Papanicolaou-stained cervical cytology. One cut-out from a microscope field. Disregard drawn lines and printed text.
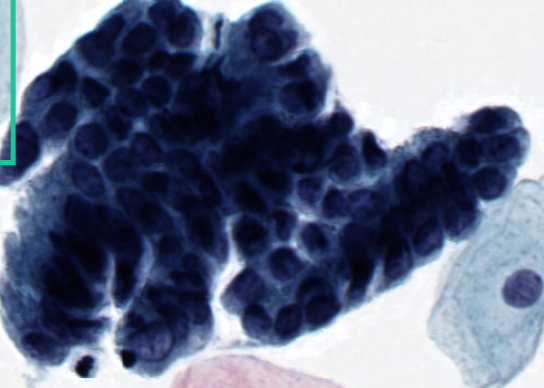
This shows endocervical glandular cell(s).